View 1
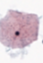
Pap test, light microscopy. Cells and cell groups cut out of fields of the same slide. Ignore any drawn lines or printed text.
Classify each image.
Interpretation: superficial squamous cell(s).
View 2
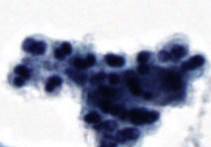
Read as polymorphonuclear neutrophil(s).
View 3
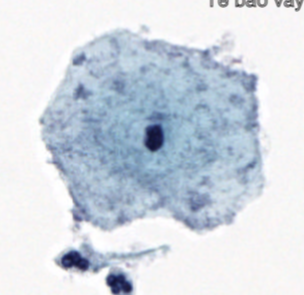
Superficial squamous cell(s).
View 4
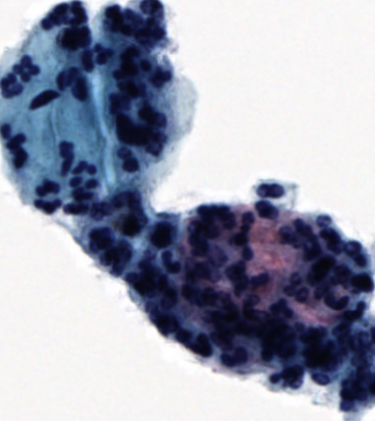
Interpretation: polymorphonuclear neutrophil(s).
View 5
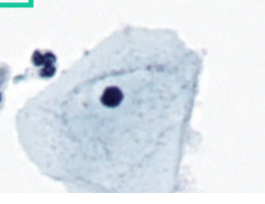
This shows superficial squamous cell(s).